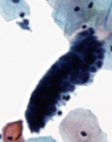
Pap test, light microscopy.
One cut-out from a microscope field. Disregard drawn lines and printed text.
Read as endocervical cell(s).